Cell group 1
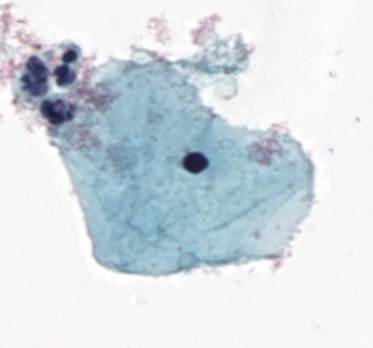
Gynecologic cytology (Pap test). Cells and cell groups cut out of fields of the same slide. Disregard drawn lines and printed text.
This shows superficial squamous cell(s).
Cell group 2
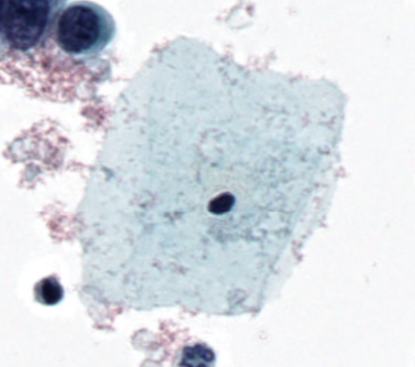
This shows superficial squamous cell(s).
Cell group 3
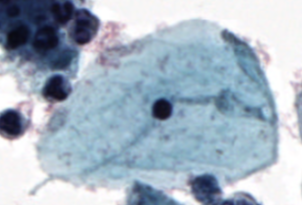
The finding here is superficial squamous cell(s).
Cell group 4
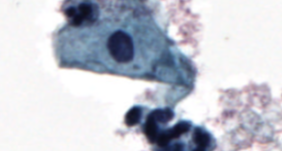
This shows intermediate squamous cell(s).
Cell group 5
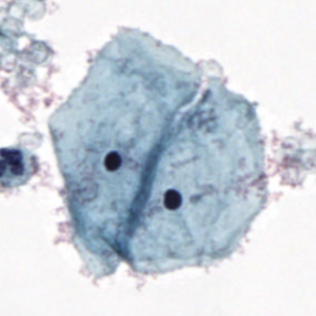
This shows superficial squamous cell(s).
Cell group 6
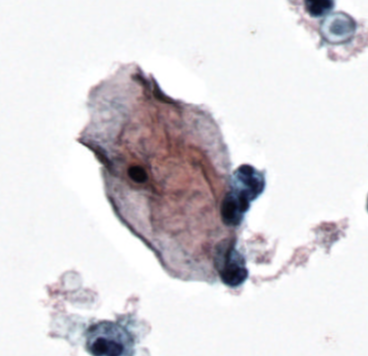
Interpretation: superficial squamous cell(s).
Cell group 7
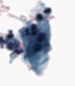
Endocervical cell(s). Category: normal cellular component.
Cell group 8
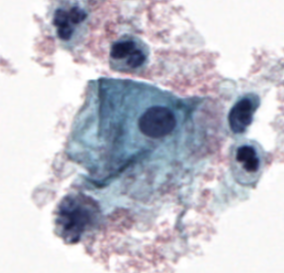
Seen here: intermediate squamous cell(s) (category: normal cellular component).